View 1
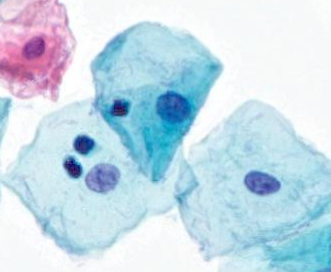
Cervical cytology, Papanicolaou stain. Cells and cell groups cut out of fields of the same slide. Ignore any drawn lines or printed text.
The finding here is intermediate squamous cell(s).
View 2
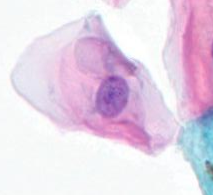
This shows atypical squamous cells of undetermined significance (ASC-US).
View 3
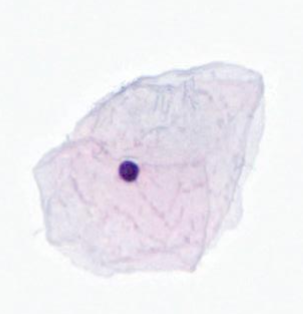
Superficial squamous cell(s).
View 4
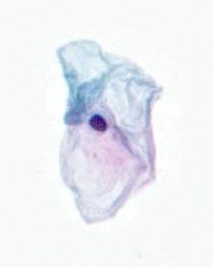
The finding here is superficial squamous cell(s).
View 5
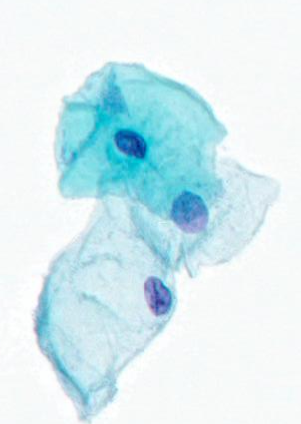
The finding here is intermediate squamous cell(s).
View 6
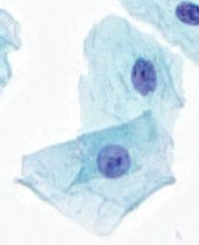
This shows intermediate squamous cell(s).
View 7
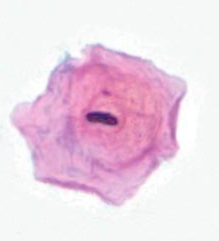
Superficial squamous cell(s). Category: normal cellular component.
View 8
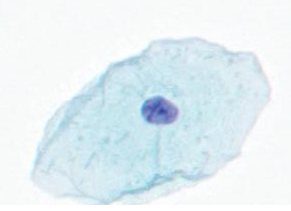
Interpretation: intermediate squamous cell(s).